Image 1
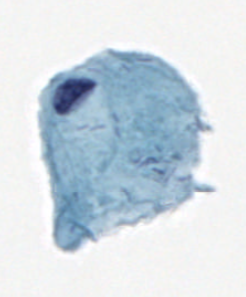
Papanicolaou-stained cervical cytology.
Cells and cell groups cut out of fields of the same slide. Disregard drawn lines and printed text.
{"finding": "intermediate squamous cell(s)", "category": "normal cellular component"}
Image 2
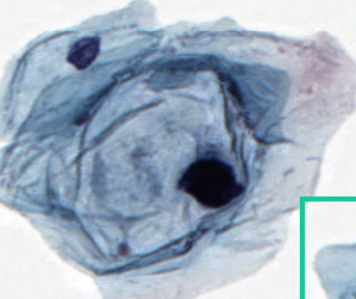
{"finding": "ASC-US", "category": "epithelial cell abnormality, squamous"}
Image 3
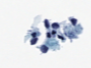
{"finding": "neutrophil(s)"}
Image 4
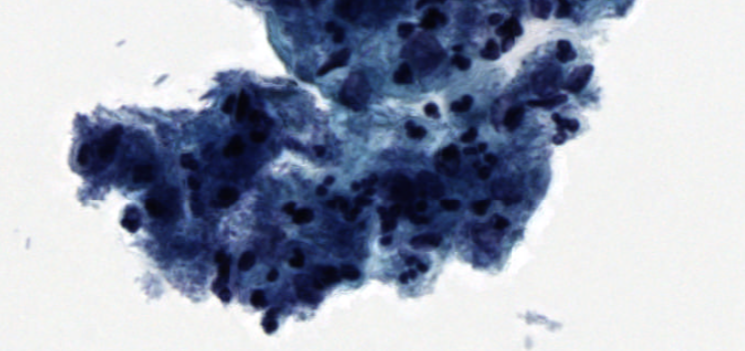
{"finding": "neutrophil(s)"}
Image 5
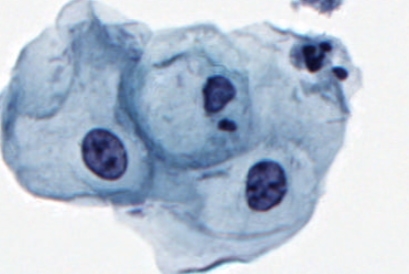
{"finding": "LSIL", "category": "epithelial cell abnormality, squamous"}